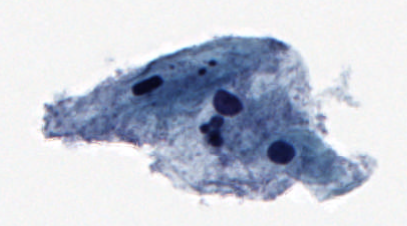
Cervical cytology, Papanicolaou stain.
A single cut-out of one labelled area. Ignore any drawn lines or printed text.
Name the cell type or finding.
Shift in flora suggestive of bacterial vaginosis. Category: organism.